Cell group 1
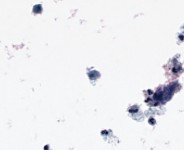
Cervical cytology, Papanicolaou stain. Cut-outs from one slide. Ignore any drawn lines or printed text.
Trichomonas vaginalis. Category: organism.
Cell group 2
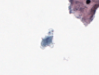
Interpretation: Trichomonas vaginalis.
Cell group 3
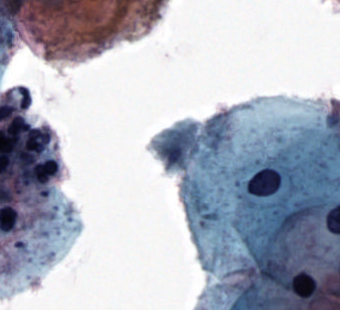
Trichomonas vaginalis. Category: organism.
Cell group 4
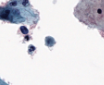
Trichomonas vaginalis.
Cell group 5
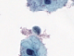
This shows Trichomonas vaginalis.